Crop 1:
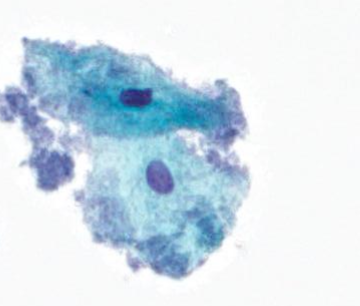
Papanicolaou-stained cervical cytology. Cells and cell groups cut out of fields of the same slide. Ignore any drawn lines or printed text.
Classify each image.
This shows Gardnerella vaginalis.
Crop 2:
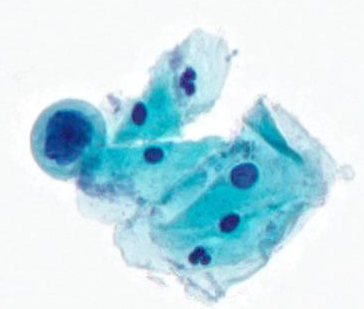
Seen here: HSIL (category: epithelial cell abnormality, squamous).
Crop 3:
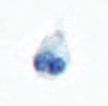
Neutrophil(s).
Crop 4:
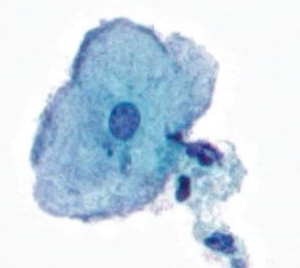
Seen here: Gardnerella vaginalis (category: organism).
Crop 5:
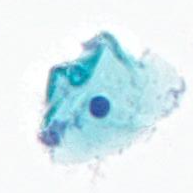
Intermediate squamous cell(s). Category: normal cellular component.
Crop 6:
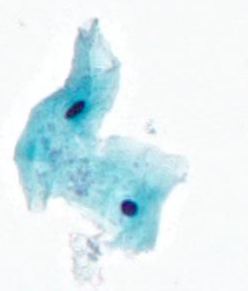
Read as superficial squamous cell(s).